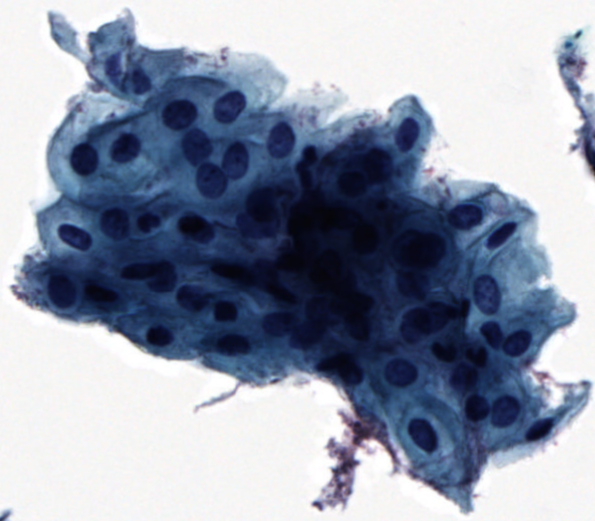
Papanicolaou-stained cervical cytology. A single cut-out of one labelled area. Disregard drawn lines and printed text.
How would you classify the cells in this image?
Squamous metaplasia.